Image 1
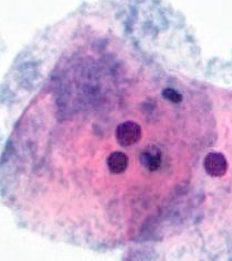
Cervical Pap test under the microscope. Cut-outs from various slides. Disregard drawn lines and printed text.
Finding: shift in flora suggestive of bacterial vaginosis
Category: organism
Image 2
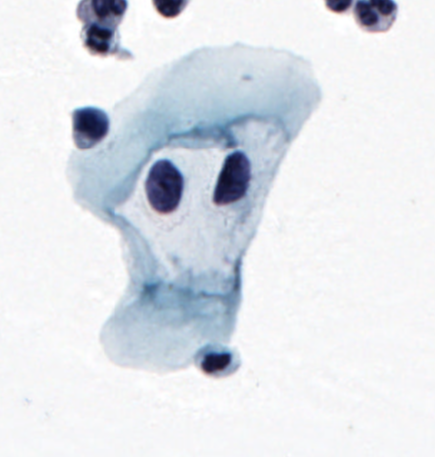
Finding: ASC-US
Category: epithelial cell abnormality, squamous